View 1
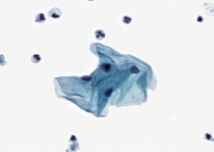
Pap test, light microscopy.
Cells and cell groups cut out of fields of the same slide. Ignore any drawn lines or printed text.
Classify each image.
Interpretation: intermediate squamous cell(s).
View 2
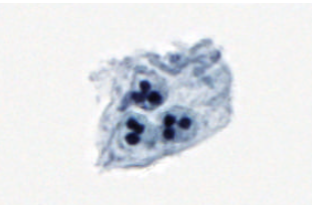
Read as polymorphonuclear neutrophil(s).
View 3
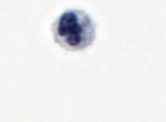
This shows polymorphonuclear neutrophil(s).
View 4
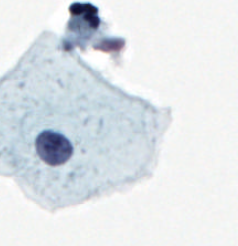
Read as intermediate squamous cell(s).
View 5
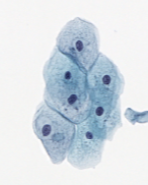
Seen here: intermediate squamous cell(s) (category: normal cellular component).
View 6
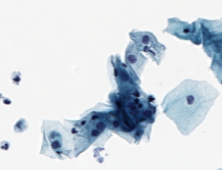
This shows intermediate squamous cell(s).